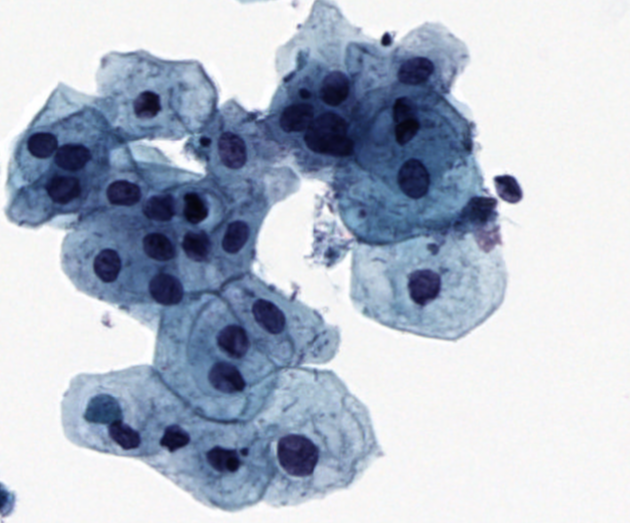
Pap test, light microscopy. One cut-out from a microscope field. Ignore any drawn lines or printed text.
Interpretation: intermediate squamous cell(s).